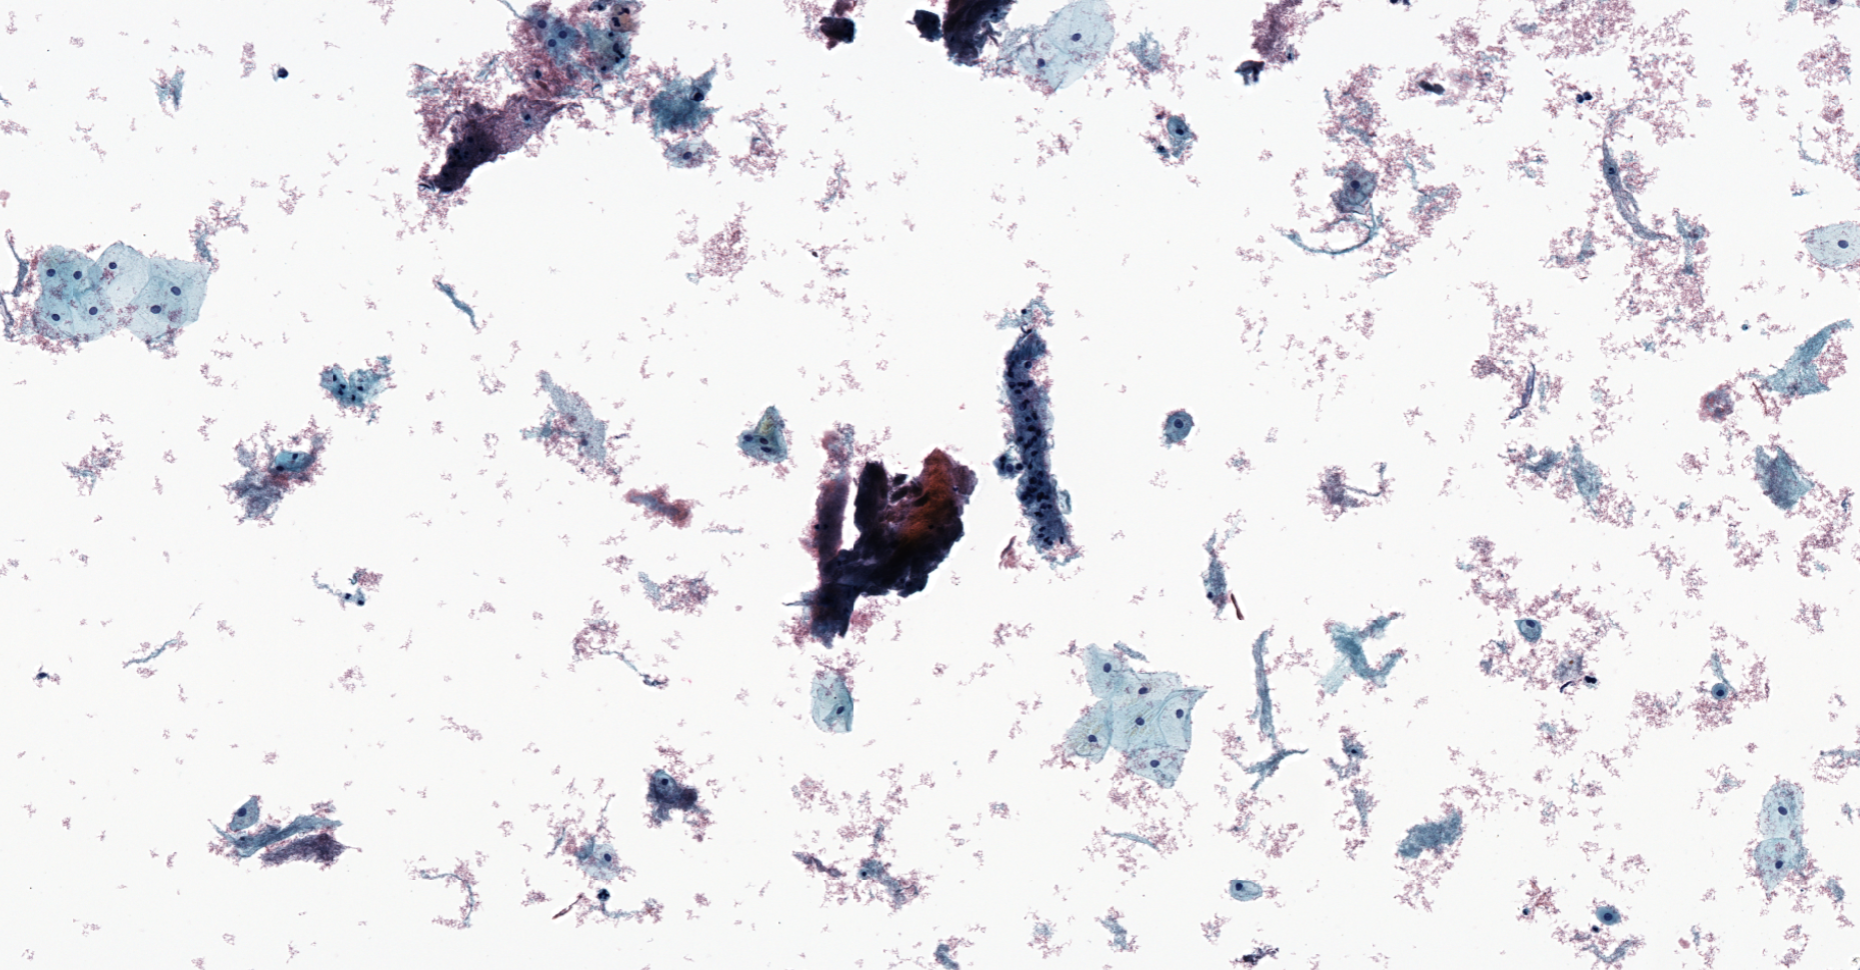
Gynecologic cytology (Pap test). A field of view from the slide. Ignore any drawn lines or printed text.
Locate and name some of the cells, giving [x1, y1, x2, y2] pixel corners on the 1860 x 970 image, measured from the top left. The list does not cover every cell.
- [1145, 394, 1243, 482]: squamous metaplasia
- [1580, 880, 1659, 958]: squamous metaplasia